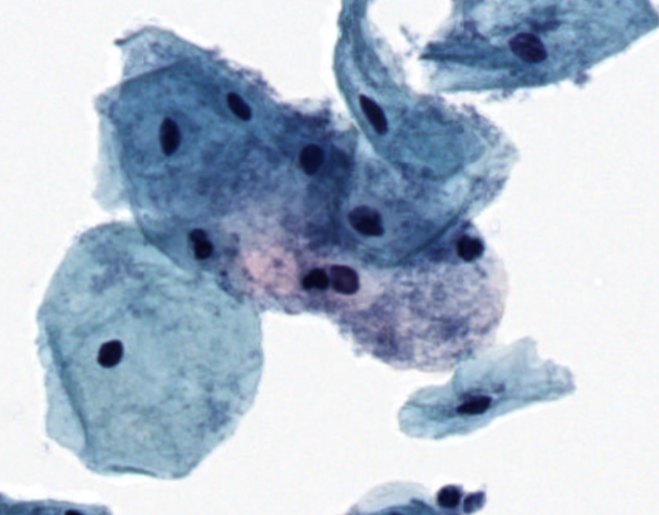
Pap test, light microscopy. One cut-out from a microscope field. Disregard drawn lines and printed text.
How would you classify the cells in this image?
Superficial squamous cell(s).